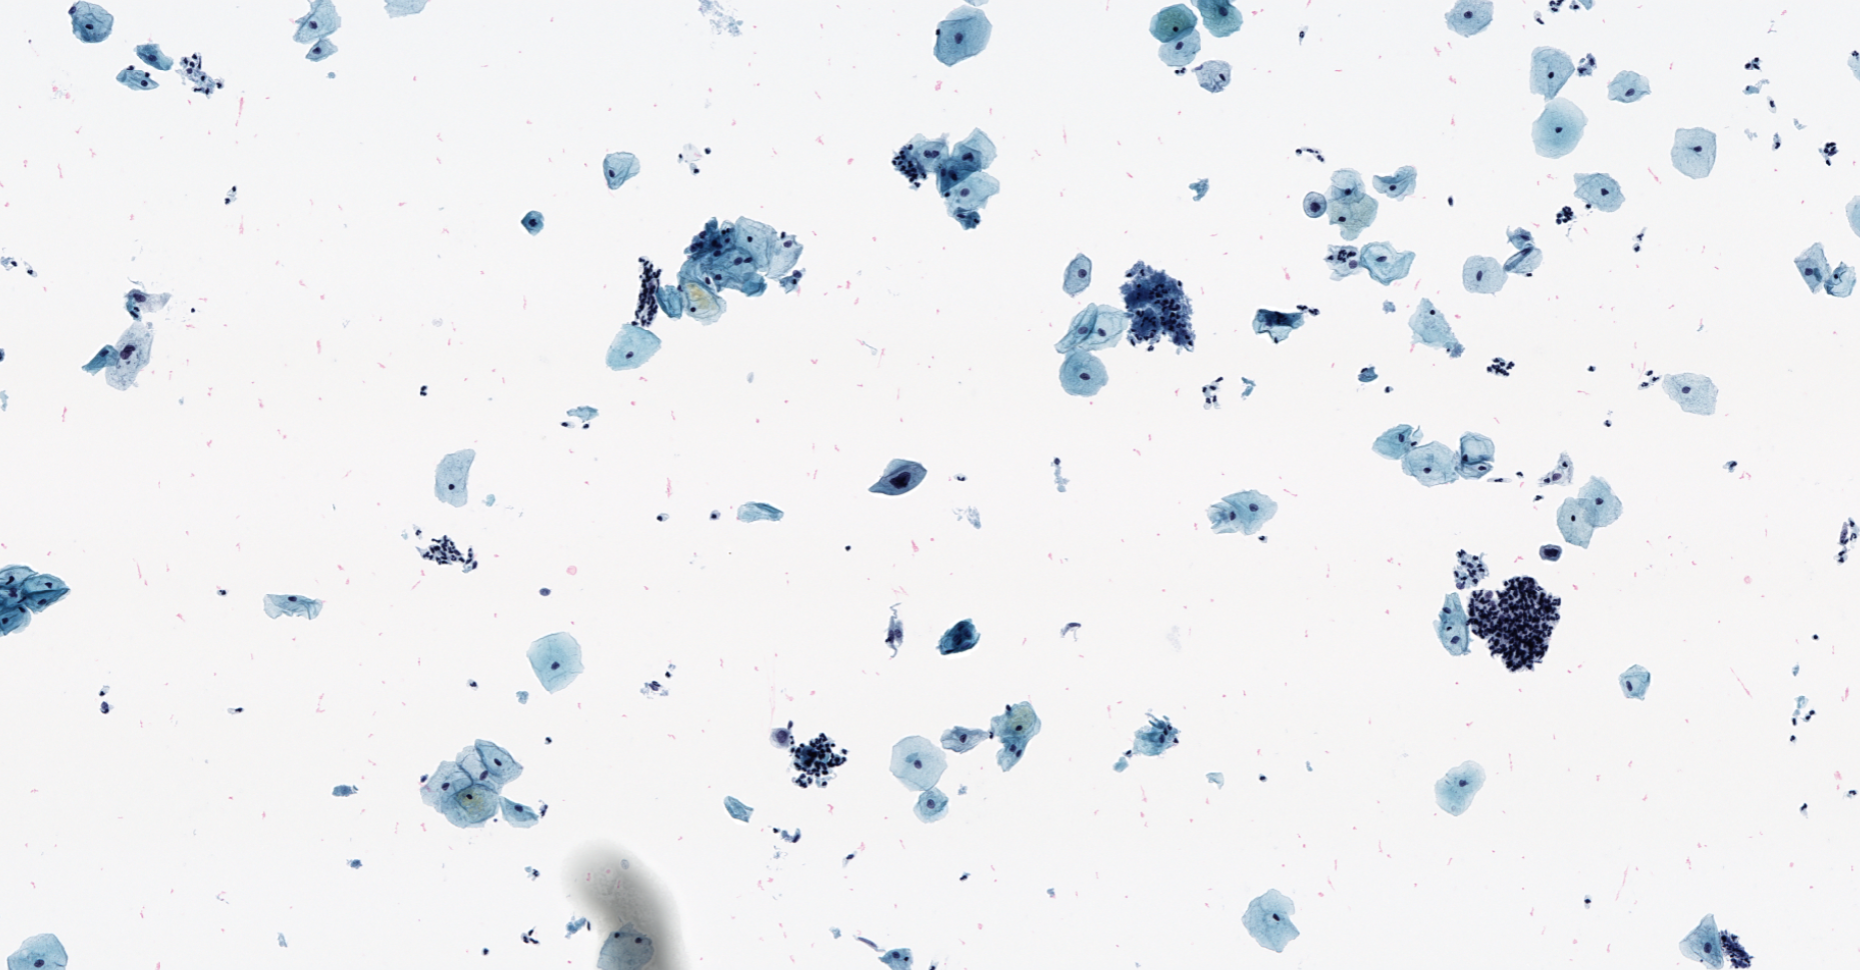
Cervical cytology, Papanicolaou stain.
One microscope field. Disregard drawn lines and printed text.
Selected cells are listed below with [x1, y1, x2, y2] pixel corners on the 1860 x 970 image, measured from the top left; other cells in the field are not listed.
- [857, 425, 955, 521]: atypical squamous cells, cannot exclude HSIL (ASC-H)
- [1272, 165, 1353, 231]: parabasal cell(s)
- [1522, 534, 1573, 581]: atypical squamous cells, cannot exclude HSIL (ASC-H)